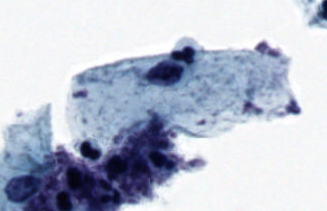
Cervical Pap test under the microscope.
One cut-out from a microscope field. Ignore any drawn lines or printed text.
Finding: intermediate squamous cell(s)
Category: normal cellular component